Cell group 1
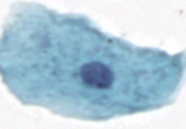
Cervical Pap test under the microscope.
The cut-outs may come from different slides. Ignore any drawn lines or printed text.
{"finding": "intermediate squamous cell(s)", "category": "normal cellular component"}
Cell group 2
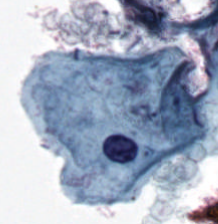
{"finding": "intermediate squamous cell(s)", "category": "normal cellular component"}
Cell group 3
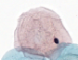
{"finding": "superficial squamous cell(s)", "category": "normal cellular component"}
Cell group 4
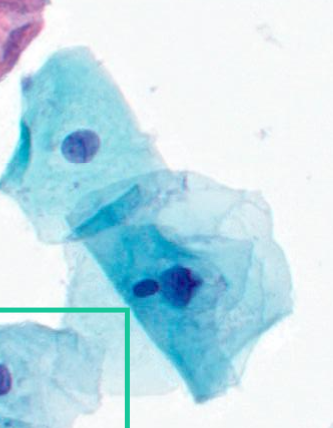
{"finding": "intermediate squamous cell(s)", "category": "normal cellular component"}